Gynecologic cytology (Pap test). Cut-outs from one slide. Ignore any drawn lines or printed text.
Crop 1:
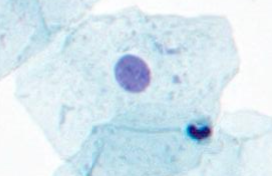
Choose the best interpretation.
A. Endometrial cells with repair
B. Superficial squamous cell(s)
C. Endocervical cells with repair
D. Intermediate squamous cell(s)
D. Intermediate squamous cell(s)
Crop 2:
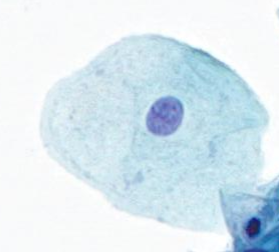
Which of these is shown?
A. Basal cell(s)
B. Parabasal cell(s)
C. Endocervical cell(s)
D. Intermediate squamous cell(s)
D. Intermediate squamous cell(s)
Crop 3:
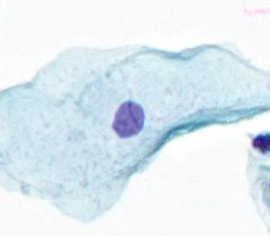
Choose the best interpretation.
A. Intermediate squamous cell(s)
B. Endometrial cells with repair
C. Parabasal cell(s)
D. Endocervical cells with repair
A. Intermediate squamous cell(s)